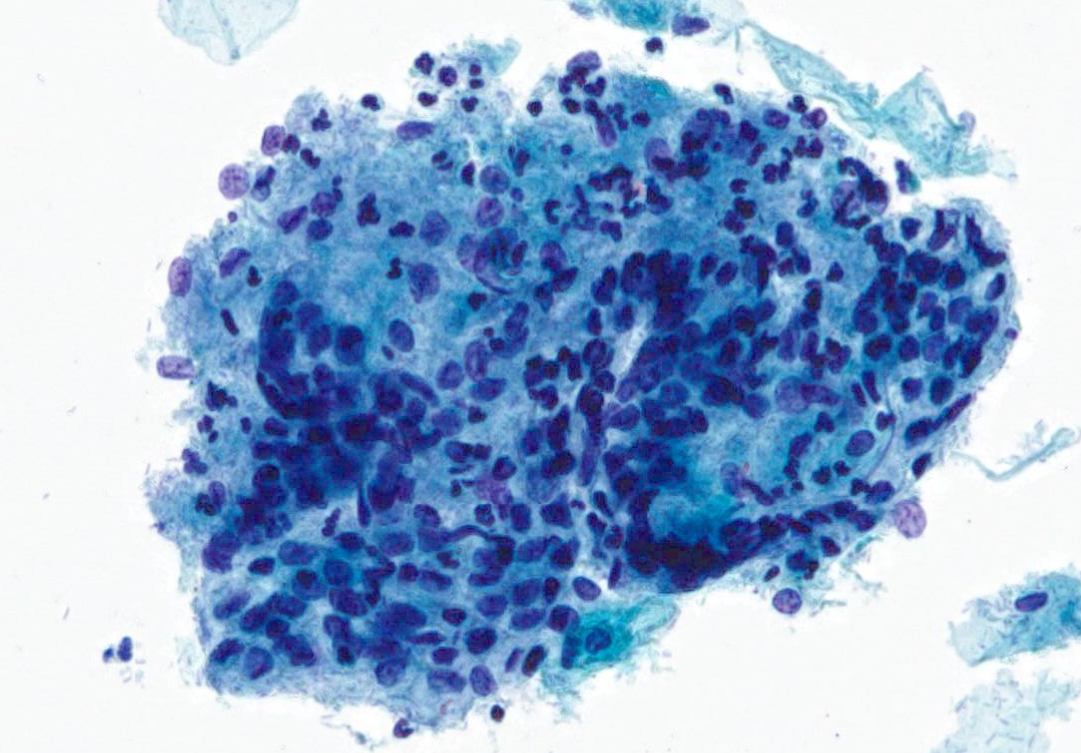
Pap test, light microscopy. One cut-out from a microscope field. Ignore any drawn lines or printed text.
The finding here is endocervical glandular cell(s).